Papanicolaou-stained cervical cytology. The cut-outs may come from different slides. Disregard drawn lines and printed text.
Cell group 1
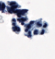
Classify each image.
Interpretation: neutrophil(s).
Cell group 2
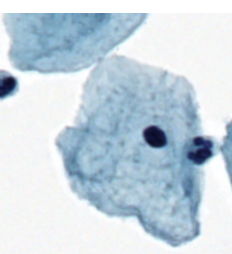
This shows intermediate squamous cell(s).
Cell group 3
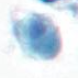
Interpretation: Trichomonas vaginalis.
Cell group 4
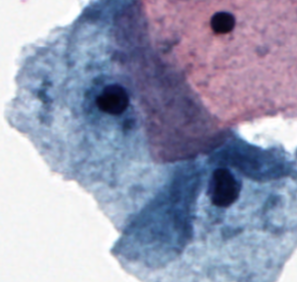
Read as Gardnerella vaginalis.
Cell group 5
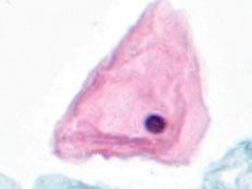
Superficial squamous cell(s). Category: normal cellular component.
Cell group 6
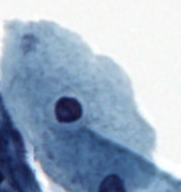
Superficial squamous cell(s).
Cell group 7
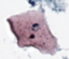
This shows superficial squamous cell(s).
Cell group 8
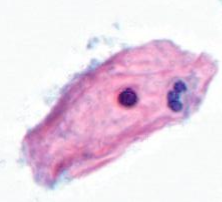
Seen here: superficial squamous cell(s) (category: normal cellular component).